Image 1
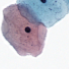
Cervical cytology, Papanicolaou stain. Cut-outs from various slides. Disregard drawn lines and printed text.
Finding: superficial squamous cell(s)
Category: normal cellular component
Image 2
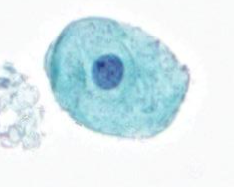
Finding: intermediate squamous cell(s)
Category: normal cellular component
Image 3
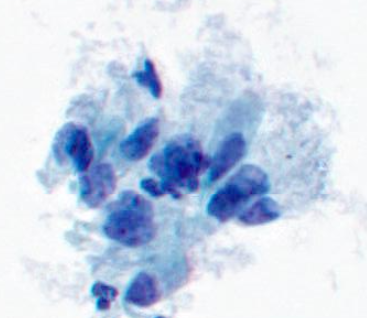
Finding: endocervical cell(s)
Category: normal cellular component
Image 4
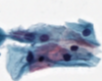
Finding: intermediate squamous cell(s)
Category: normal cellular component
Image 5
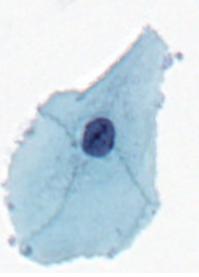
Finding: intermediate squamous cell(s)
Category: normal cellular component
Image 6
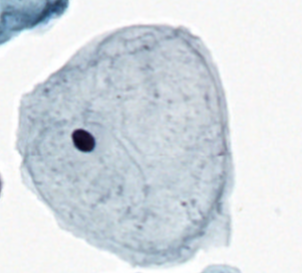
Finding: superficial squamous cell(s)
Category: normal cellular component
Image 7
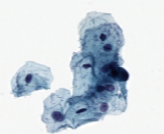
Finding: intermediate squamous cell(s)
Category: normal cellular component
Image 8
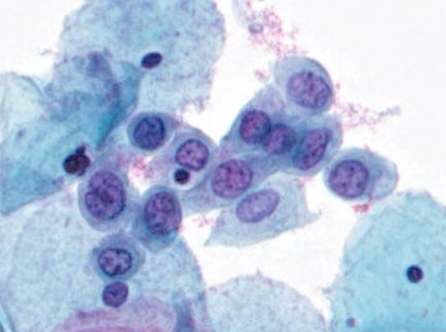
Finding: high-grade squamous intraepithelial lesion (HSIL)
Category: epithelial cell abnormality, squamous